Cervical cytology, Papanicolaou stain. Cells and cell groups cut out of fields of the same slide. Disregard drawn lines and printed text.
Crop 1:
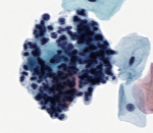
The finding here is polymorphonuclear neutrophil(s).
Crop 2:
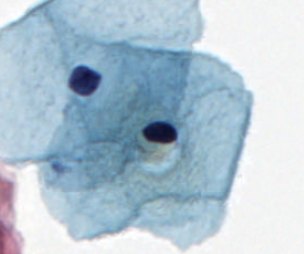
Seen here: superficial squamous cell(s) (category: normal cellular component).
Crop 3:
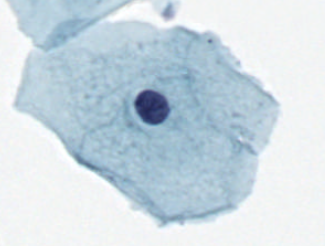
Seen here: intermediate squamous cell(s) (category: normal cellular component).
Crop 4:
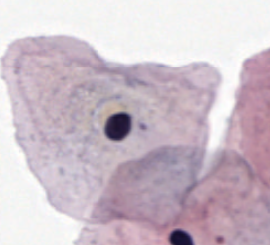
Read as superficial squamous cell(s).
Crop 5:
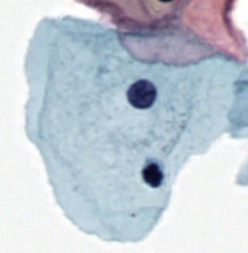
Interpretation: superficial squamous cell(s).